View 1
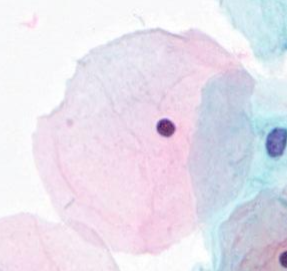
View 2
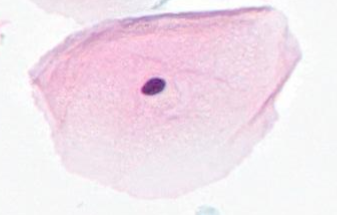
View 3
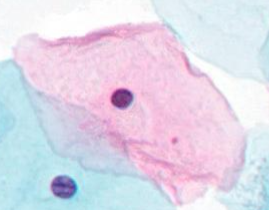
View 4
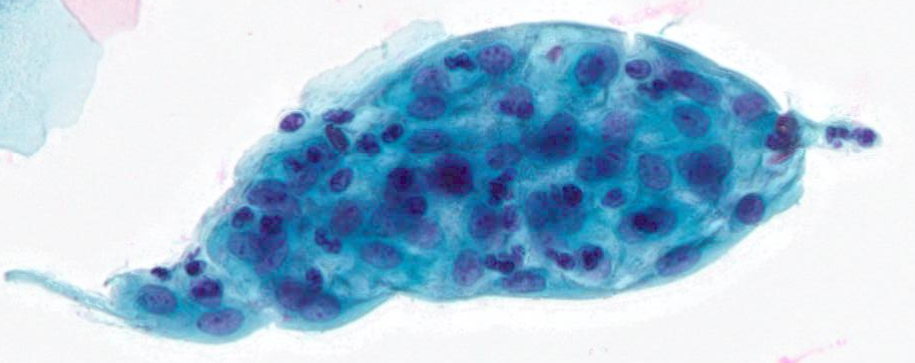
Pap test, light microscopy.
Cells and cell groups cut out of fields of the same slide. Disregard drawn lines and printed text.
View 1: superficial squamous cell(s)
View 2: superficial squamous cell(s)
View 3: superficial squamous cell(s)
View 4: squamous metaplasia